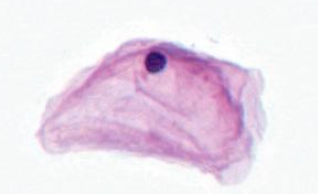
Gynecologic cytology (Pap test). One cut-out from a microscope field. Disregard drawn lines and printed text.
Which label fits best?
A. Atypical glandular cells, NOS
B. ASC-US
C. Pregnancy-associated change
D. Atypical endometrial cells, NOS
B. ASC-US